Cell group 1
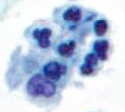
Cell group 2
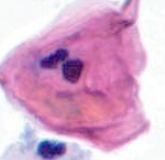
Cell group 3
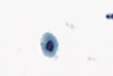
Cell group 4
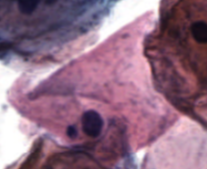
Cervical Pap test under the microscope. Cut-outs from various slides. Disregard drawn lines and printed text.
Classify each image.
Cell group 1: polymorphonuclear neutrophil(s)
Cell group 2: superficial squamous cell(s)
Cell group 3: low-grade squamous intraepithelial lesion (LSIL)
Cell group 4: superficial squamous cell(s)